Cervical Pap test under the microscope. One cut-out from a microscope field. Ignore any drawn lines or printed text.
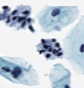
This shows neutrophil(s).